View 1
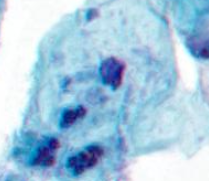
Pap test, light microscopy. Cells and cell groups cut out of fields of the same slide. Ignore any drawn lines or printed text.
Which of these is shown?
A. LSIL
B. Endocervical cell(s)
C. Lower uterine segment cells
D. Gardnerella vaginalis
D. Gardnerella vaginalis
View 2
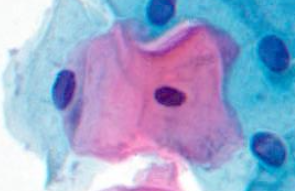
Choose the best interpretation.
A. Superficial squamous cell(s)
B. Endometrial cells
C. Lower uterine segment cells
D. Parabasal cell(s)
A. Superficial squamous cell(s)